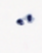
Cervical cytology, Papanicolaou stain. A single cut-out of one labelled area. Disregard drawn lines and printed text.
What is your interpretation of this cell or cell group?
Polymorphonuclear neutrophil(s).